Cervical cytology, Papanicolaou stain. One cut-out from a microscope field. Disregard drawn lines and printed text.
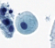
Finding: parabasal cell(s)
Category: normal cellular component